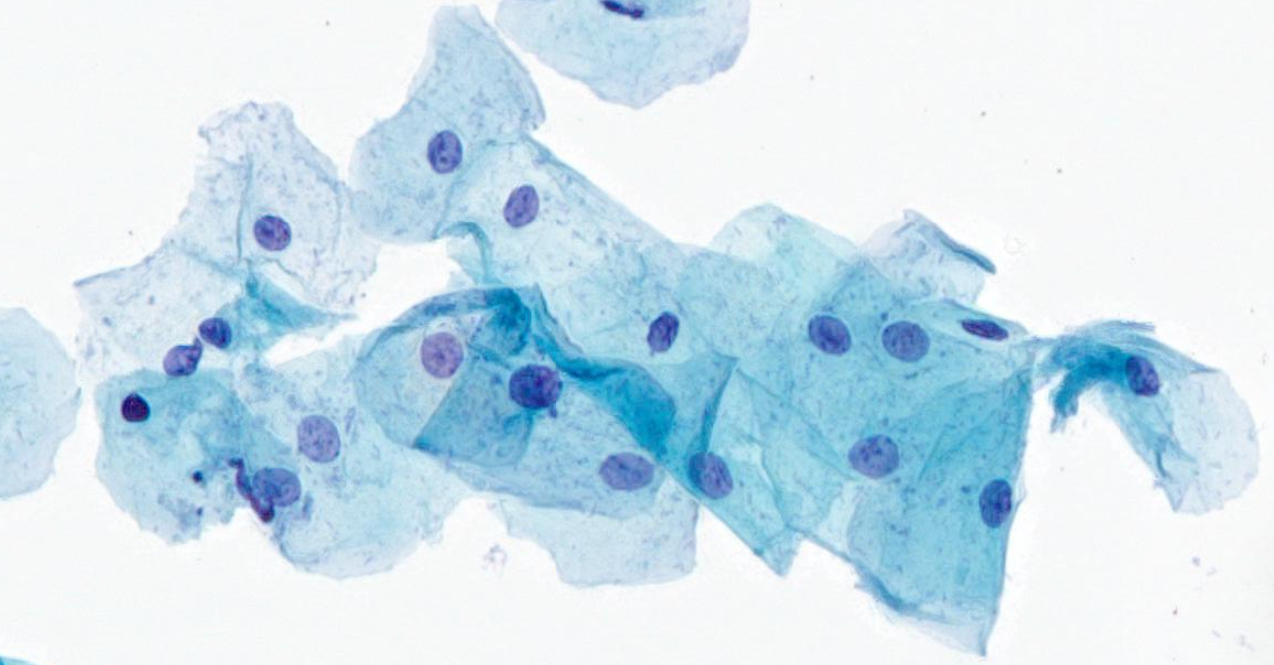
Gynecologic cytology (Pap test).
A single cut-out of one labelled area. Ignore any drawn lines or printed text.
Intermediate squamous cell(s). Category: normal cellular component.